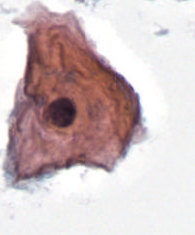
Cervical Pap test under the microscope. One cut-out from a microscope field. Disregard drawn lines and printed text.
{"finding": "superficial squamous cell(s)", "category": "normal cellular component"}